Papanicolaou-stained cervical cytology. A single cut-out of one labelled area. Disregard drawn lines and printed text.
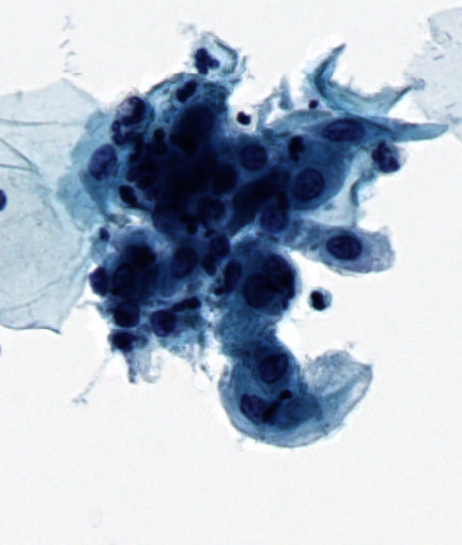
The finding here is squamous metaplasia.